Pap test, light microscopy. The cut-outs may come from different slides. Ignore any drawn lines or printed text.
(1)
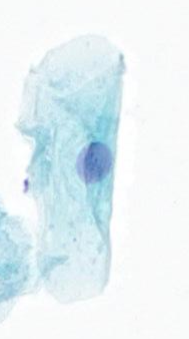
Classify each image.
This shows intermediate squamous cell(s).
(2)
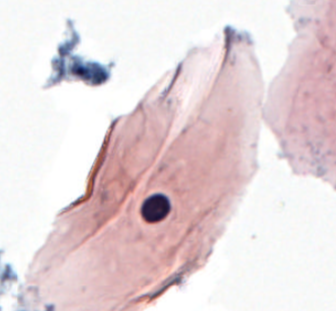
This shows superficial squamous cell(s).
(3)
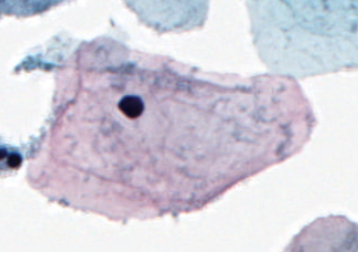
Read as superficial squamous cell(s).
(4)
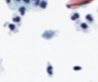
Interpretation: Trichomonas vaginalis.
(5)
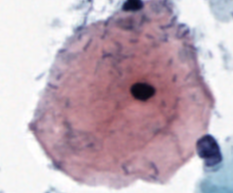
Superficial squamous cell(s).
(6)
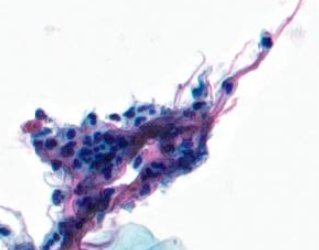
Read as neutrophil(s).
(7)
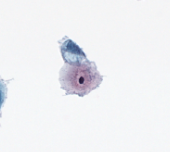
Read as squamous cell(s) with a perinuclear halo.
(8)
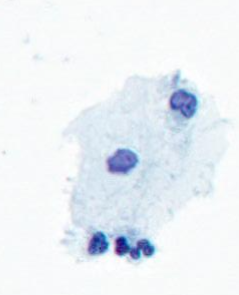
Intermediate squamous cell(s).